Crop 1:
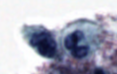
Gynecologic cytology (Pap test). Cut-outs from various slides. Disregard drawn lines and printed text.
{"finding": "neutrophil(s)"}
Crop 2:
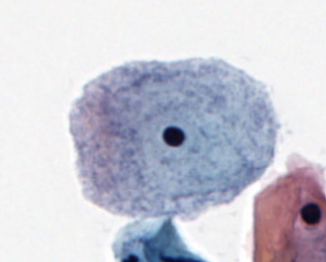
{"finding": "superficial squamous cell(s)", "category": "normal cellular component"}
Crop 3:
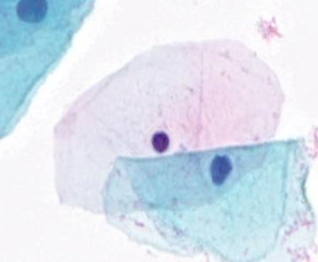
{"finding": "superficial squamous cell(s)", "category": "normal cellular component"}
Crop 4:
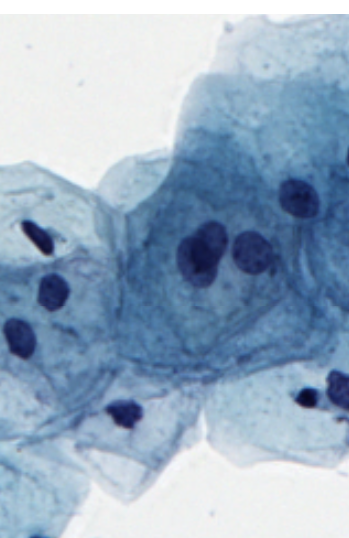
{"finding": "intermediate squamous cell(s)", "category": "normal cellular component"}
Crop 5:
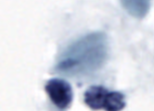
{"finding": "Trichomonas vaginalis", "category": "organism"}